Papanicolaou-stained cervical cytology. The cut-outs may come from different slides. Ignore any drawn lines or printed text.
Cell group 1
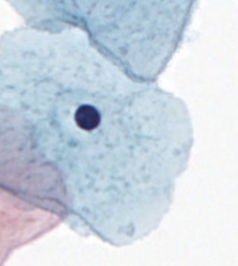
{"finding": "superficial squamous cell(s)", "category": "normal cellular component"}
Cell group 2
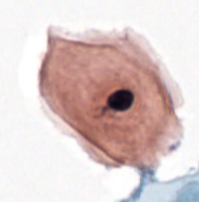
{"finding": "superficial squamous cell(s)", "category": "normal cellular component"}